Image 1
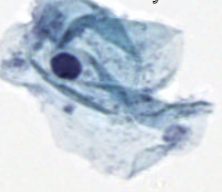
Gynecologic cytology (Pap test).
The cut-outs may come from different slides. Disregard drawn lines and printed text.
Interpretation: intermediate squamous cell(s).
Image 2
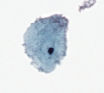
Seen here: superficial squamous cell(s) (category: normal cellular component).